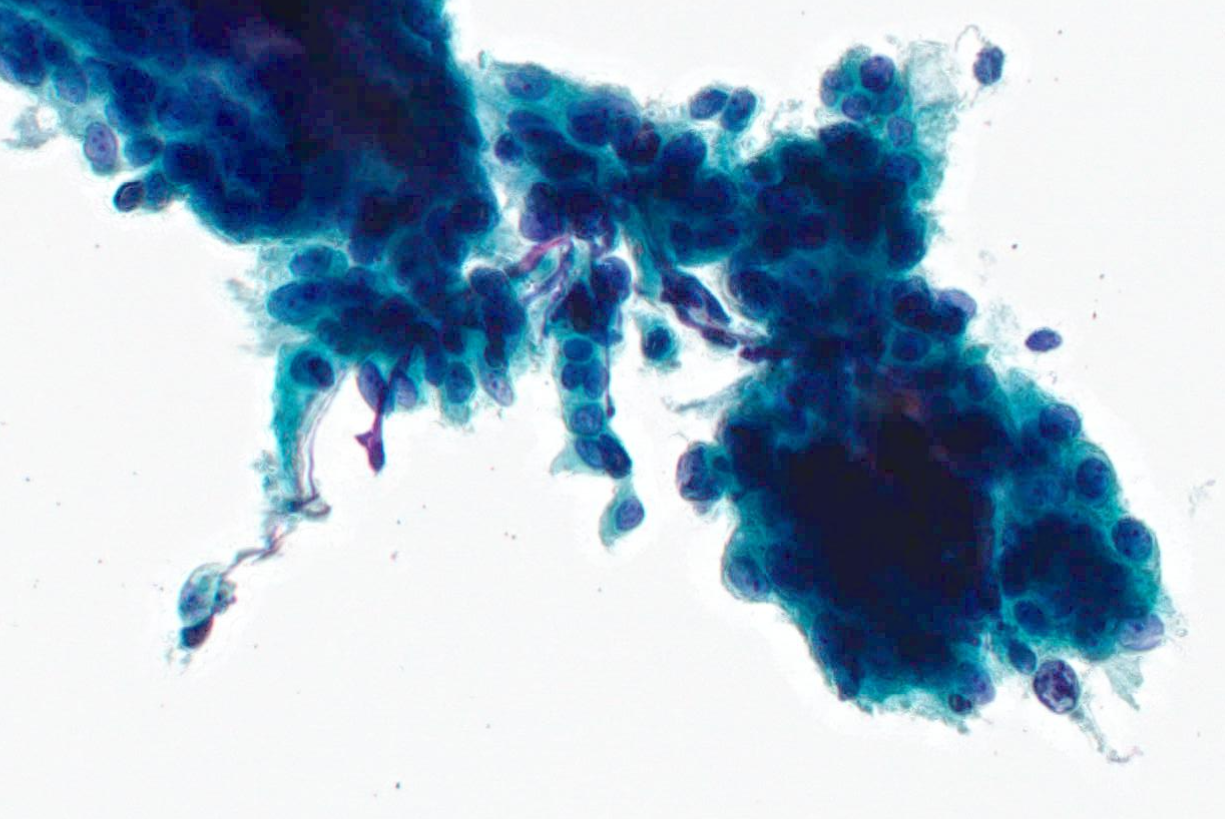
Pap test, light microscopy.
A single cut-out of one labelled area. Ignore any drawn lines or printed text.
This shows ASC-H.